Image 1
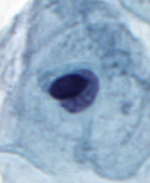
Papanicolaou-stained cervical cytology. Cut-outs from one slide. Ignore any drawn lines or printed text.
The finding here is intermediate squamous cell(s).
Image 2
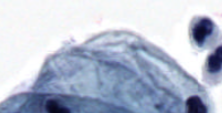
The finding here is superficial squamous cell(s).
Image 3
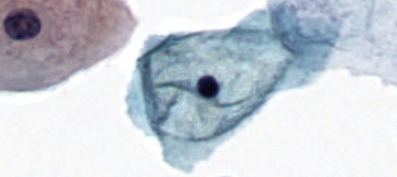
Read as superficial squamous cell(s).